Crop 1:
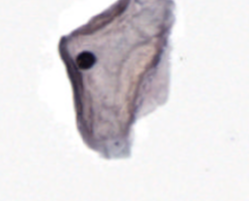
Gynecologic cytology (Pap test).
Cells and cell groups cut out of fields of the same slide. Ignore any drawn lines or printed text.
Seen here: superficial squamous cell(s) (category: normal cellular component).
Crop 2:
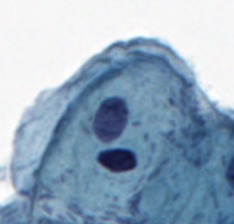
This shows intermediate squamous cell(s).
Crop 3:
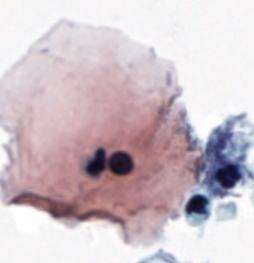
This shows superficial squamous cell(s).